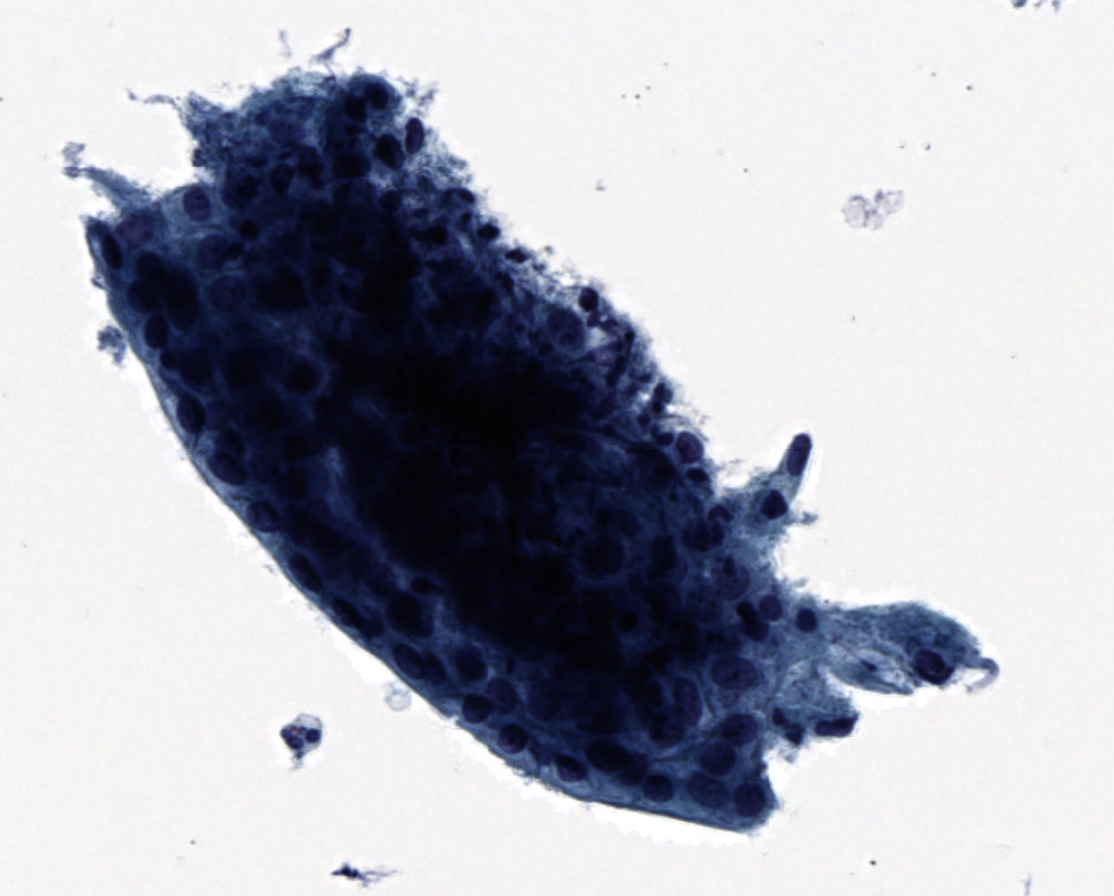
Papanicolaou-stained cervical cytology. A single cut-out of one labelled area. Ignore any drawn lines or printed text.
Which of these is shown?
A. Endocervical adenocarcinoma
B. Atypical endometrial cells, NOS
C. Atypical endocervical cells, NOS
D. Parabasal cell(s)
D. Parabasal cell(s)